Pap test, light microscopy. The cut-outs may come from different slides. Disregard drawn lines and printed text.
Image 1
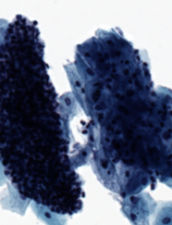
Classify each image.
This shows polymorphonuclear neutrophil(s).
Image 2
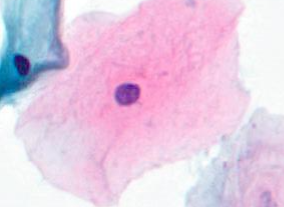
Interpretation: superficial squamous cell(s).